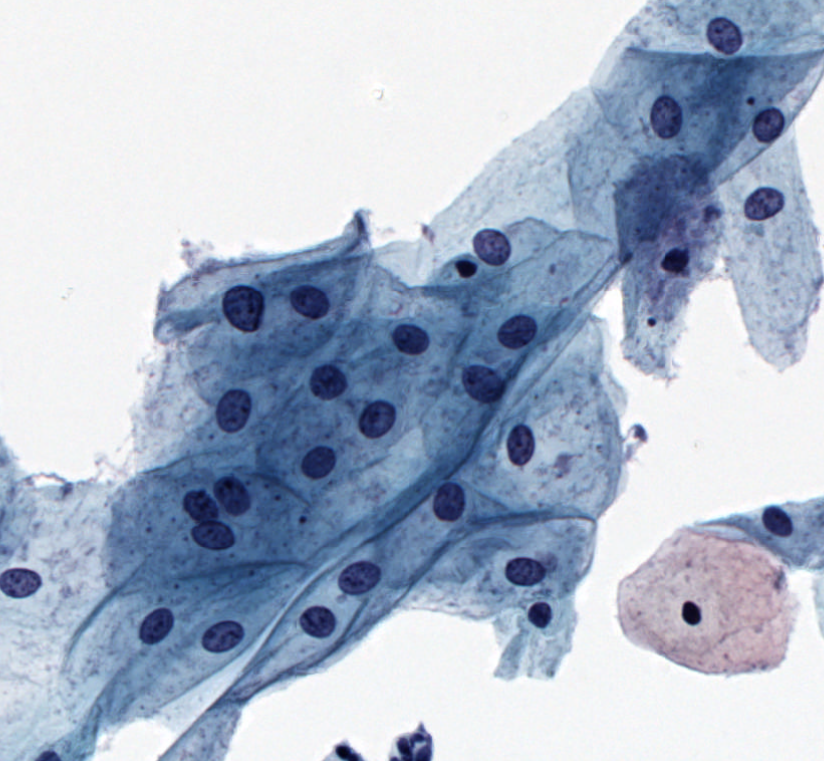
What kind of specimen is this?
Pap test, light microscopy.
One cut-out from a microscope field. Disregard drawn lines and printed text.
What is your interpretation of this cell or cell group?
Read as intermediate squamous cell(s).